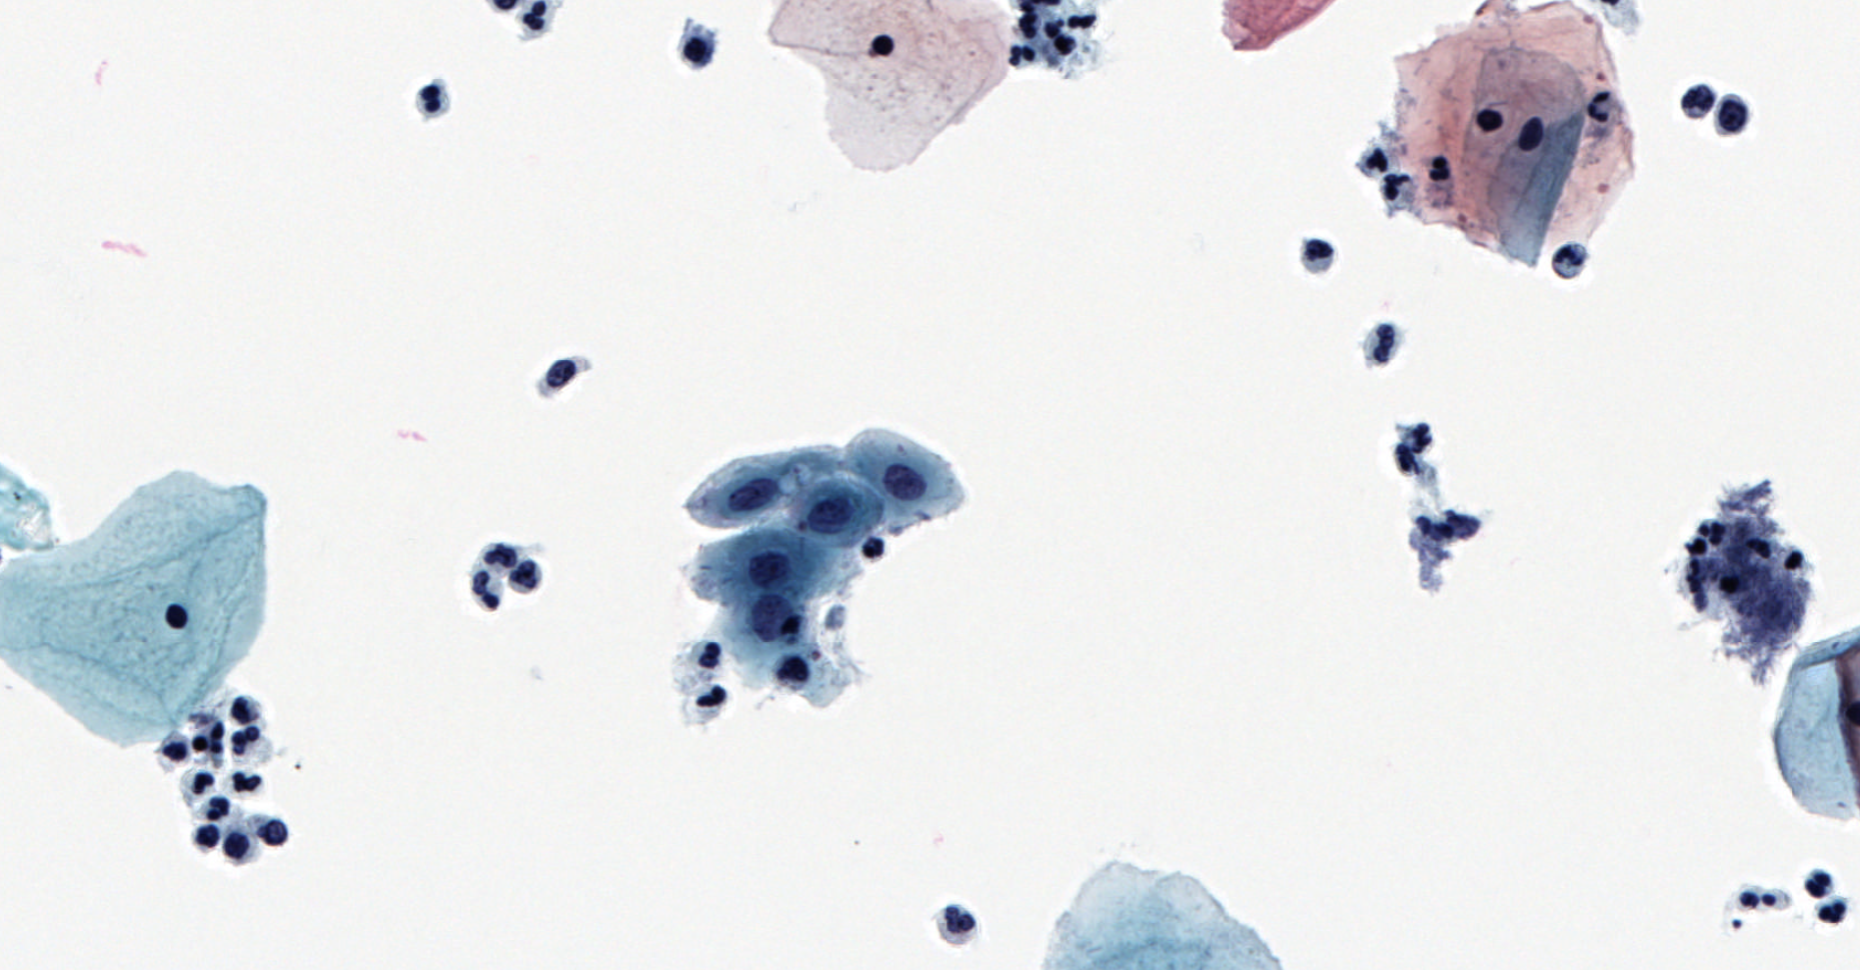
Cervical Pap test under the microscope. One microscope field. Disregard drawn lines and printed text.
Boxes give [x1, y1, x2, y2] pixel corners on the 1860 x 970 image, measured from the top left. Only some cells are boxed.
1. Superficial squamous cell(s): [0, 434, 336, 790]
2. Superficial squamous cell(s): [1342, 0, 1600, 265]